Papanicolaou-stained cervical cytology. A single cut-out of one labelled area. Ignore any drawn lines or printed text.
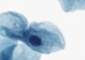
ASC-US.